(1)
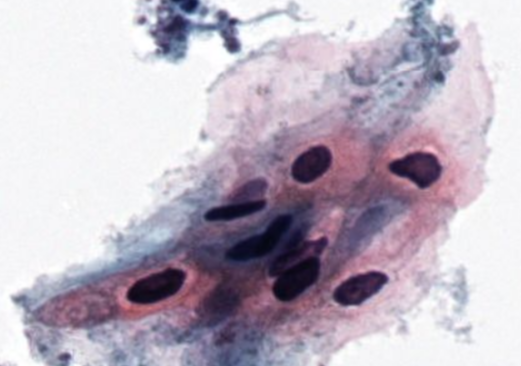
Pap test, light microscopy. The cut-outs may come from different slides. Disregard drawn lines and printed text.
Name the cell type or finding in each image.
Interpretation: squamous cell carcinoma (SCC).
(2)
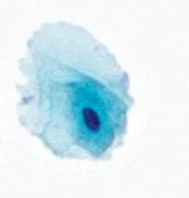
This shows superficial squamous cell(s).
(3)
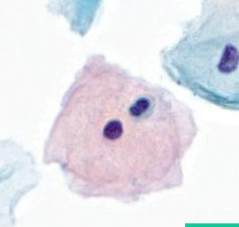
Read as superficial squamous cell(s).
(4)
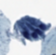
Endocervical cell(s). Category: normal cellular component.
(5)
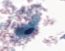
Read as squamous metaplasia.
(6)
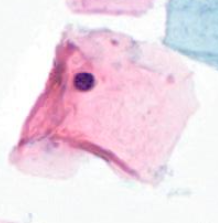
This shows superficial squamous cell(s).
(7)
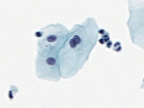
The finding here is intermediate squamous cell(s).
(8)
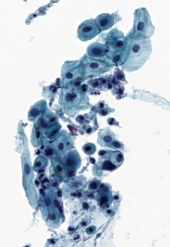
The finding here is parabasal cell(s).